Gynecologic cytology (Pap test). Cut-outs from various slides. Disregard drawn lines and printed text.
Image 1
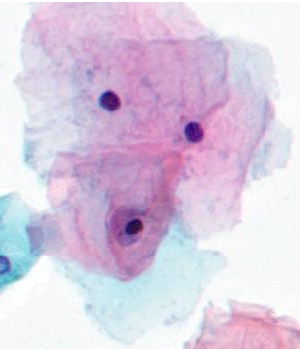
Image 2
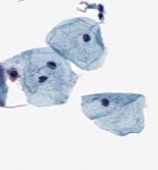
Image 1: superficial squamous cell(s)
Image 2: intermediate squamous cell(s)